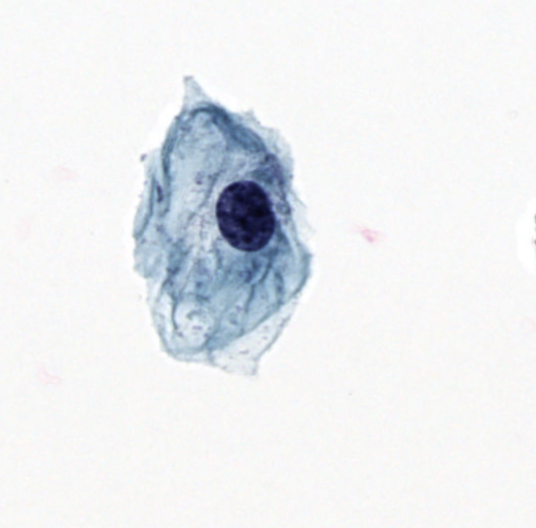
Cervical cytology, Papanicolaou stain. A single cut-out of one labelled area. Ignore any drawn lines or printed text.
Seen here: LSIL (category: epithelial cell abnormality, squamous).